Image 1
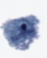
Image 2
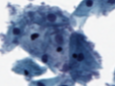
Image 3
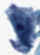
Papanicolaou-stained cervical cytology.
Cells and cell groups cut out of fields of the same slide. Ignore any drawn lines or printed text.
Image 1: Gardnerella vaginalis
Image 2: Gardnerella vaginalis
Image 3: Gardnerella vaginalis